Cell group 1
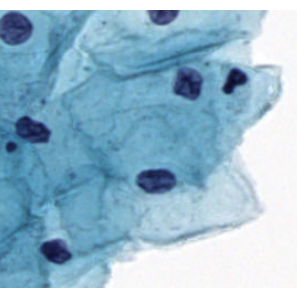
Cervical Pap test under the microscope.
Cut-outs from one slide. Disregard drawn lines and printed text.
Intermediate squamous cell(s).
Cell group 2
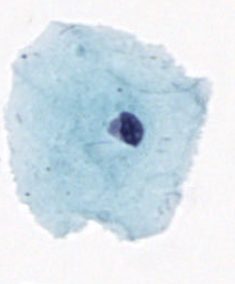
The finding here is intermediate squamous cell(s).
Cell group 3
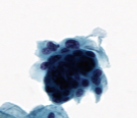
High-grade squamous intraepithelial lesion (HSIL).